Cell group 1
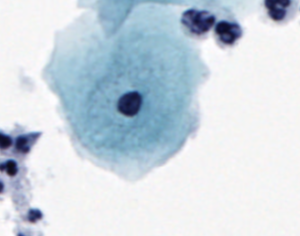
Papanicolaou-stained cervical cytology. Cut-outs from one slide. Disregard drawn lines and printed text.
Read as superficial squamous cell(s).
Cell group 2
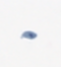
Seen here: Trichomonas vaginalis (category: organism).
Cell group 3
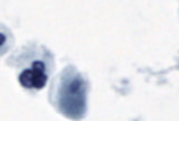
Trichomonas vaginalis.